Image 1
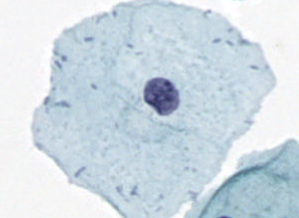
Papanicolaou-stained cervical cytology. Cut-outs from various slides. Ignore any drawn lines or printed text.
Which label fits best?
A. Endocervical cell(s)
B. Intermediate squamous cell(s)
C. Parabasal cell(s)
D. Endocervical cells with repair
B. Intermediate squamous cell(s)
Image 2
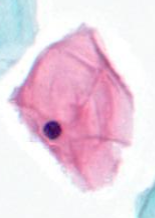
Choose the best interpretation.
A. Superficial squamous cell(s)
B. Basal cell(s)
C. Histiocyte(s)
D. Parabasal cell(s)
A. Superficial squamous cell(s)
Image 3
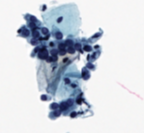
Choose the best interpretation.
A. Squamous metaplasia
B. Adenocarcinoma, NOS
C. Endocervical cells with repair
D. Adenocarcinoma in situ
A. Squamous metaplasia